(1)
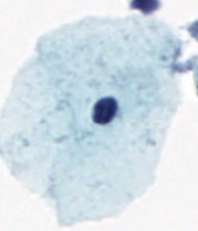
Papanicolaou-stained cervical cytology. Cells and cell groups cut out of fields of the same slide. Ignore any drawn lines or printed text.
Interpretation: superficial squamous cell(s).
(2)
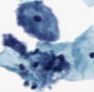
Seen here: Gardnerella vaginalis (shift in flora suggestive of bacterial vaginosis) (category: organism).
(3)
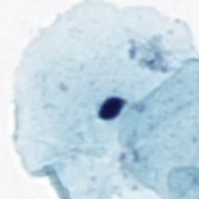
Superficial squamous cell(s).
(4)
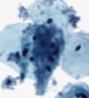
This shows Gardnerella vaginalis (shift in flora suggestive of bacterial vaginosis).
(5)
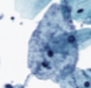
Seen here: Gardnerella vaginalis (shift in flora suggestive of bacterial vaginosis) (category: organism).
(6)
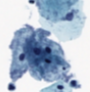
This shows Gardnerella vaginalis (shift in flora suggestive of bacterial vaginosis).
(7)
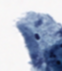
Gardnerella vaginalis (shift in flora suggestive of bacterial vaginosis).
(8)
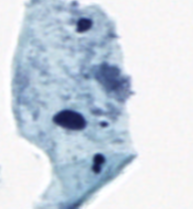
This shows superficial squamous cell(s).